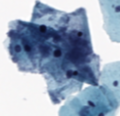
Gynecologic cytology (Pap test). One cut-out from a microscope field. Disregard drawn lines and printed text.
Gardnerella vaginalis (shift in flora suggestive of bacterial vaginosis). Category: organism.